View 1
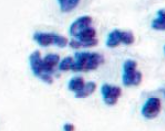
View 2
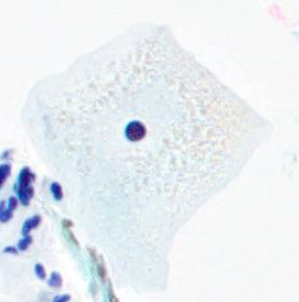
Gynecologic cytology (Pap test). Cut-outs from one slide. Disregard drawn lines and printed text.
View 1: neutrophil(s)
View 2: superficial squamous cell(s)